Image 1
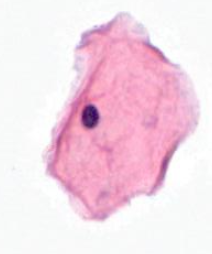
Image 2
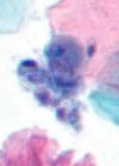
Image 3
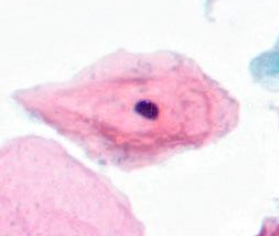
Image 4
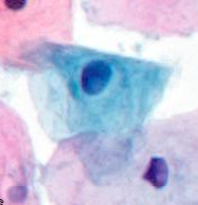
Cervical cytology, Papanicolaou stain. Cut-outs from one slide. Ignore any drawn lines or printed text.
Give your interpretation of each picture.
Image 1: superficial squamous cell(s)
Image 2: Trichomonas vaginalis
Image 3: superficial squamous cell(s)
Image 4: intermediate squamous cell(s)